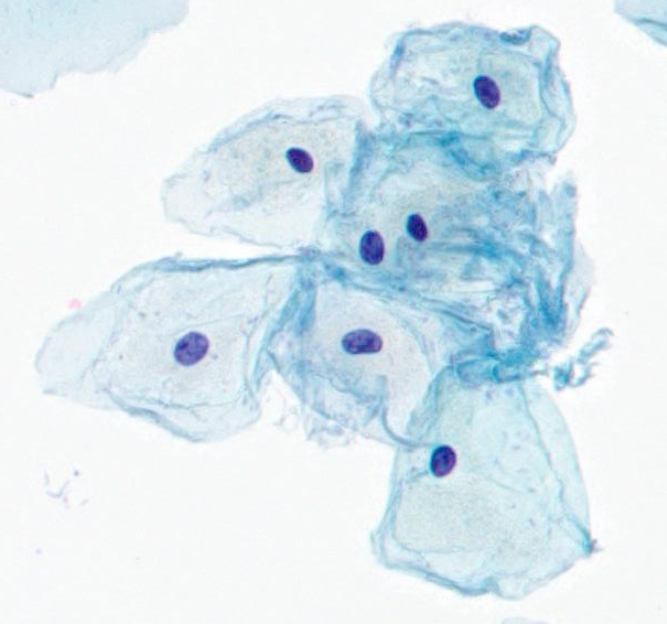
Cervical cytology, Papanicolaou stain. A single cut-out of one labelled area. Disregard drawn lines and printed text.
Finding: superficial squamous cell(s)
Category: normal cellular component